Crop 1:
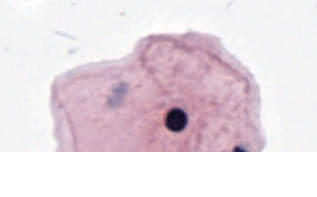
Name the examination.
Pap test, light microscopy.
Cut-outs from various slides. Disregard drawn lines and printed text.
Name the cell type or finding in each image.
Superficial squamous cell(s).
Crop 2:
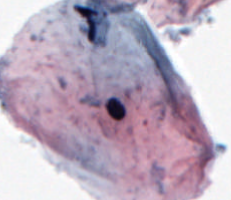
This shows superficial squamous cell(s).
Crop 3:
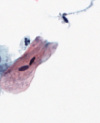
Seen here: superficial squamous cell(s) (category: normal cellular component).